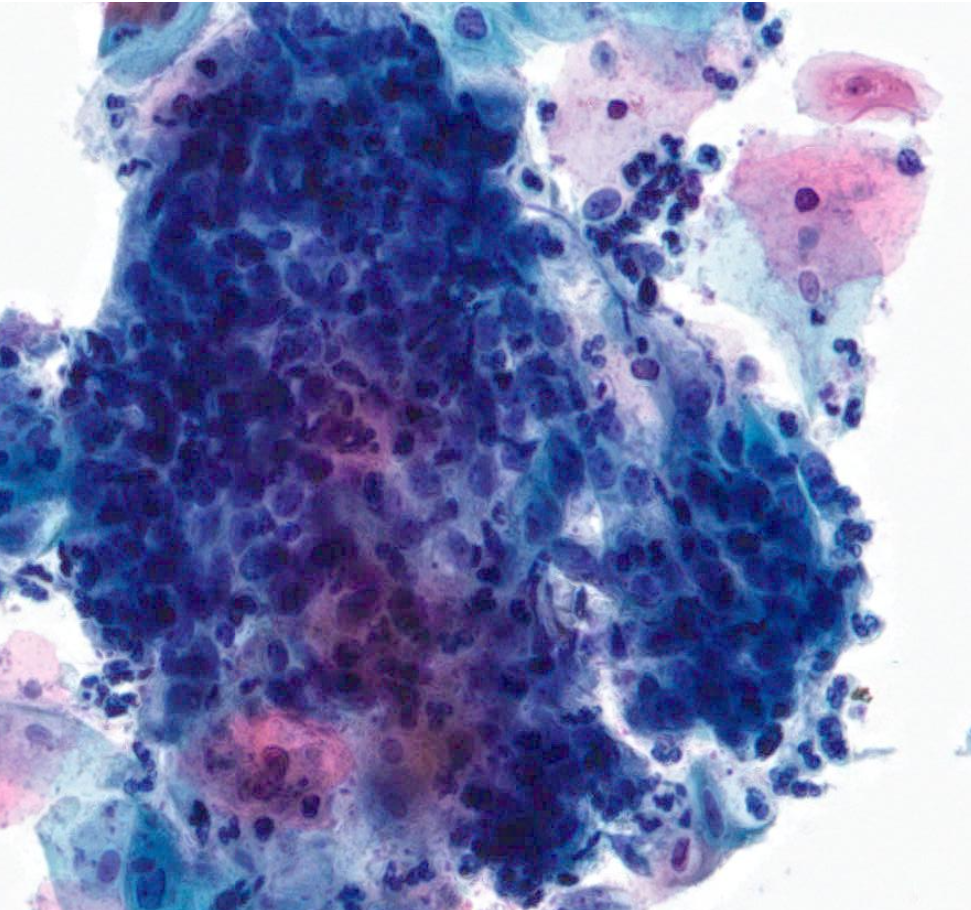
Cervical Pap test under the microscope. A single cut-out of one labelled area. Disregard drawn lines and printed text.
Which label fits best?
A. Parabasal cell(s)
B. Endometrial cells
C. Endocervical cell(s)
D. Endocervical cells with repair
B. Endometrial cells